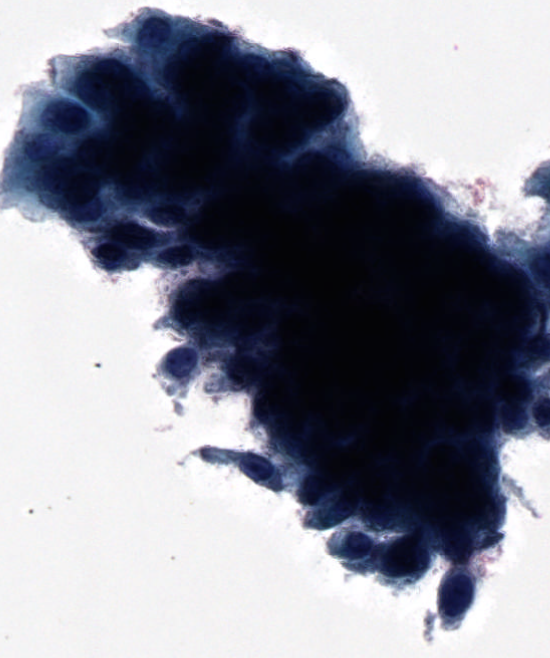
Papanicolaou-stained cervical cytology.
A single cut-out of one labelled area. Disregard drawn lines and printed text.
Seen here: parabasal cell(s) (category: normal cellular component).